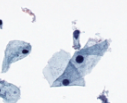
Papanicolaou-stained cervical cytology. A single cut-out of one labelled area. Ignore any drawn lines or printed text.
The finding here is superficial squamous cell(s).